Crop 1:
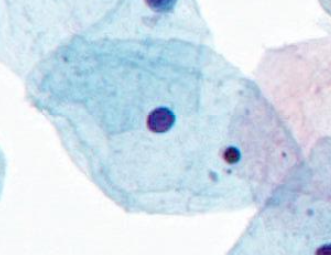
Cervical Pap test under the microscope.
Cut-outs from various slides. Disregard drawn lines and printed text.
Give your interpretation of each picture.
Superficial squamous cell(s).
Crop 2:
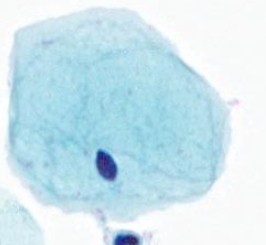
Seen here: superficial squamous cell(s) (category: normal cellular component).
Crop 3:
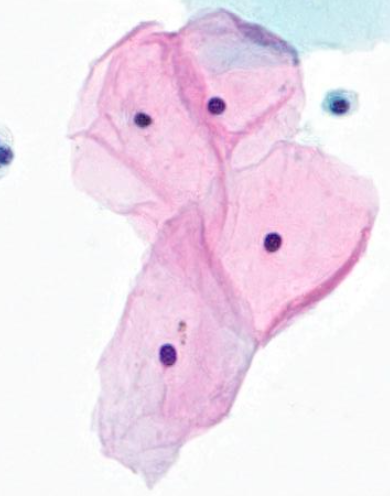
This shows superficial squamous cell(s).
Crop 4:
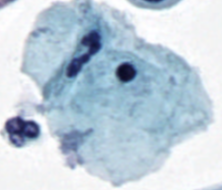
Superficial squamous cell(s). Category: normal cellular component.
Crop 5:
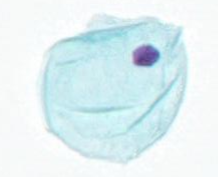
This shows intermediate squamous cell(s).